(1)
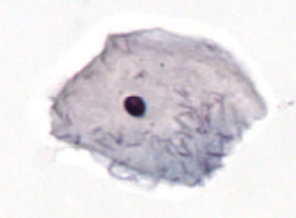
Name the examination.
Pap test, light microscopy.
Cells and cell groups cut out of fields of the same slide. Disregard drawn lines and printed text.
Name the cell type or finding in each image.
Superficial squamous cell(s). Category: normal cellular component.
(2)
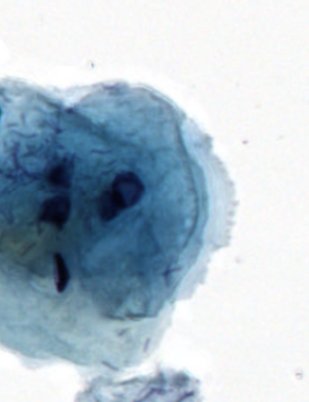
Interpretation: intermediate squamous cell(s).
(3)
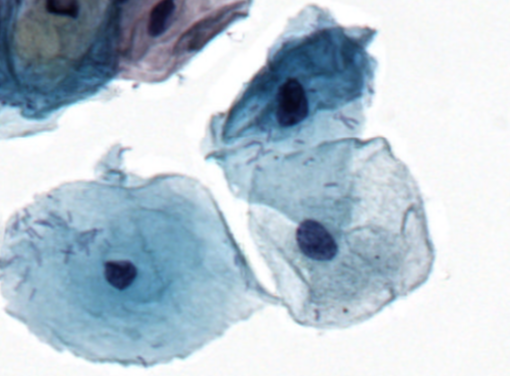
This shows intermediate squamous cell(s).
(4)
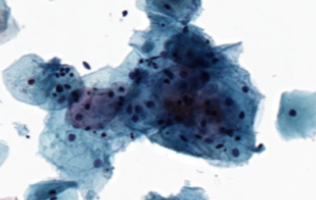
This shows superficial squamous cell(s).